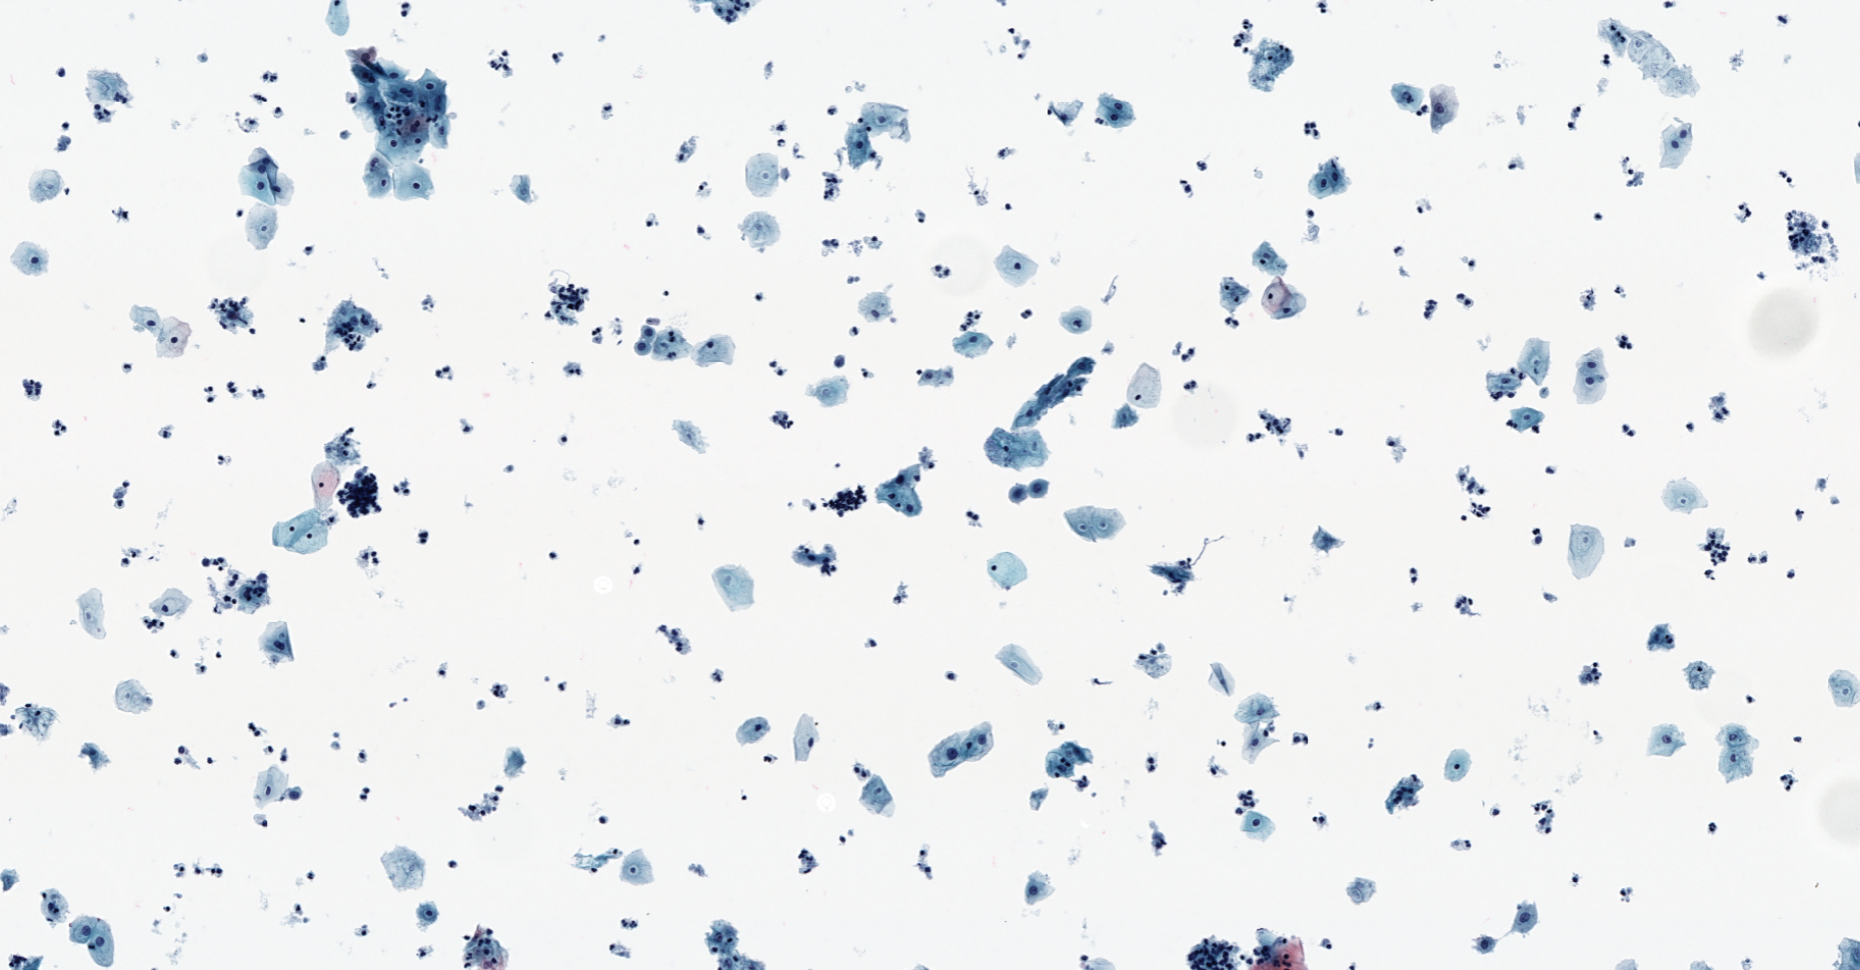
Gynecologic cytology (Pap test).
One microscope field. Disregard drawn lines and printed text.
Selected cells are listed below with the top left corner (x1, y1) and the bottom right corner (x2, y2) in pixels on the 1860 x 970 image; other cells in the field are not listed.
Atypical squamous cells of undetermined significance (ASC-US) at x1=862, y1=446, x2=954, y2=529
Parabasal cell(s) at x1=999, y1=453, x2=1066, y2=512